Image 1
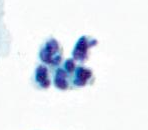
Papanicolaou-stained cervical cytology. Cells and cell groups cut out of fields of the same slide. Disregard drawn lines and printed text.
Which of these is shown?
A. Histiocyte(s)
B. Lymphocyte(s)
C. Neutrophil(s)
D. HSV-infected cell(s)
C. Neutrophil(s)
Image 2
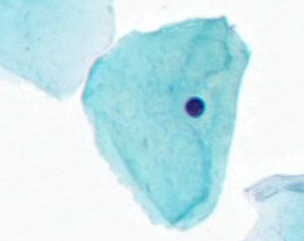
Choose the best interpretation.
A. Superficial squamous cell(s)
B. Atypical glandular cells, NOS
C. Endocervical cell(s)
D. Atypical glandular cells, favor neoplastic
A. Superficial squamous cell(s)
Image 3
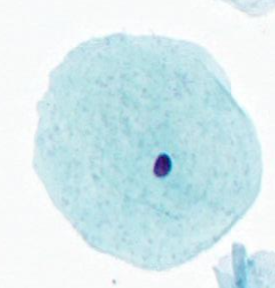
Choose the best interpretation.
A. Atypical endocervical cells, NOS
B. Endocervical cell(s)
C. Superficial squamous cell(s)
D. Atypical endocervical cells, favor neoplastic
C. Superficial squamous cell(s)